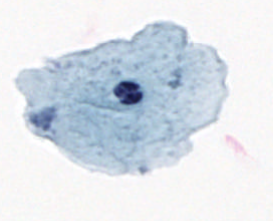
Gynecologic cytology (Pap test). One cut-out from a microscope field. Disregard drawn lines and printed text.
The finding here is superficial squamous cell(s).